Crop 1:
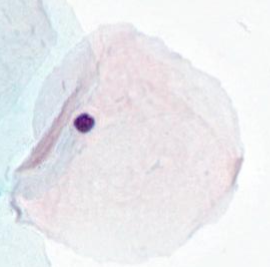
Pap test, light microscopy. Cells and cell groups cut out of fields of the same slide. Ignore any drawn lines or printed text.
Superficial squamous cell(s). Category: normal cellular component.
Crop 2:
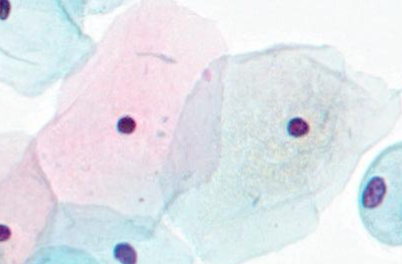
This shows superficial squamous cell(s).
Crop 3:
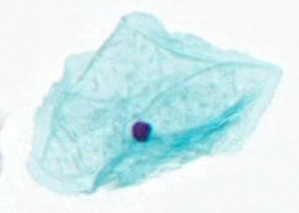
Interpretation: superficial squamous cell(s).
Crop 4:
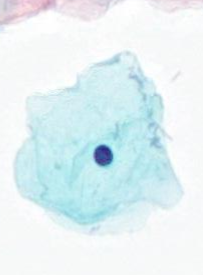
The finding here is superficial squamous cell(s).
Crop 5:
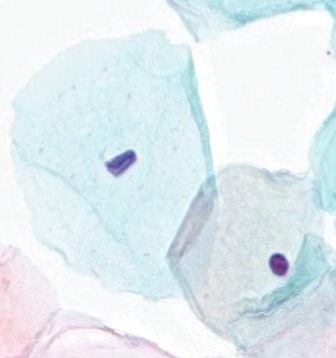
This shows superficial squamous cell(s).